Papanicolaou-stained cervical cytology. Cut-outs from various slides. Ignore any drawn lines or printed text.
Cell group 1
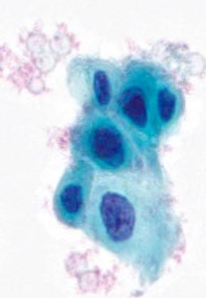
High-grade squamous intraepithelial lesion (HSIL).
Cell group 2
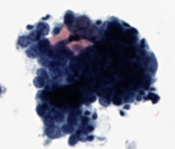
Endometrial cells.
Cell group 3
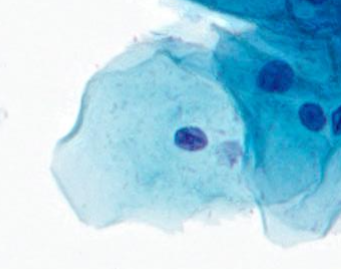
Intermediate squamous cell(s). Category: normal cellular component.
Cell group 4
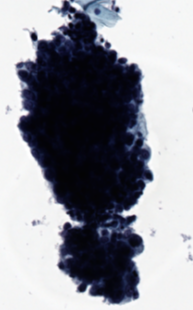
The finding here is endocervical glandular cell(s).
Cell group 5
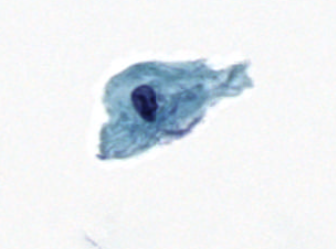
Seen here: intermediate squamous cell(s) (category: normal cellular component).
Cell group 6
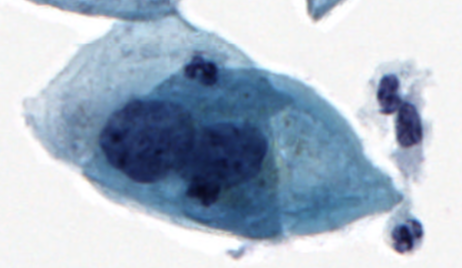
Atypical squamous cells, cannot exclude HSIL (ASC-H).
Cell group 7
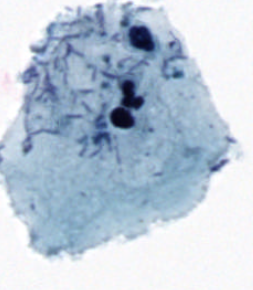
Seen here: superficial squamous cell(s) (category: normal cellular component).
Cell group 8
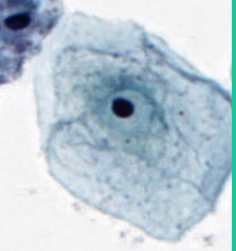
Interpretation: superficial squamous cell(s).